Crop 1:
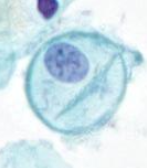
Pap test, light microscopy.
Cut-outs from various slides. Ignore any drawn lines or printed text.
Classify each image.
Squamous metaplasia.
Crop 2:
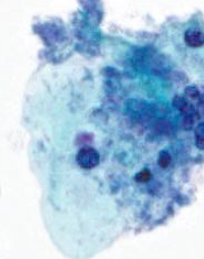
Read as Gardnerella vaginalis (shift in flora suggestive of bacterial vaginosis).
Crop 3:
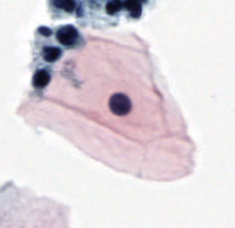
Interpretation: superficial squamous cell(s).
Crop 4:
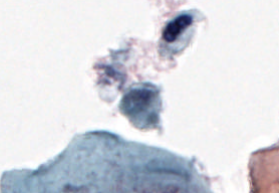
This shows Trichomonas vaginalis.
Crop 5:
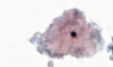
Superficial squamous cell(s).